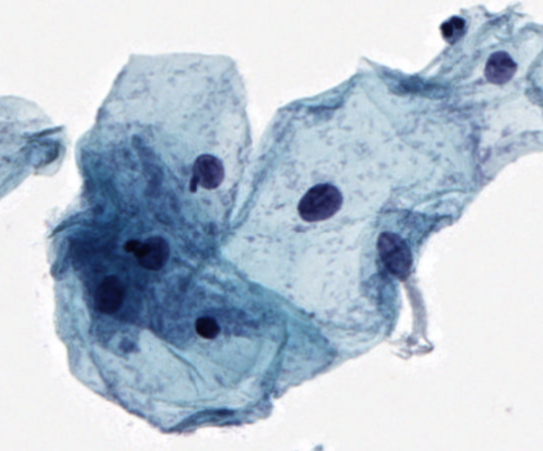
Papanicolaou-stained cervical cytology.
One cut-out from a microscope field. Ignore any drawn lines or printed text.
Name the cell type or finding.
Interpretation: intermediate squamous cell(s).